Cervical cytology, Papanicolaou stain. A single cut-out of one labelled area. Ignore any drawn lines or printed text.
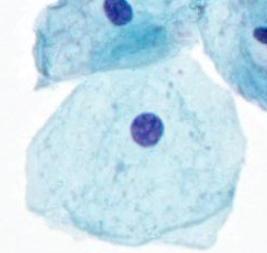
Finding: intermediate squamous cell(s)
Category: normal cellular component